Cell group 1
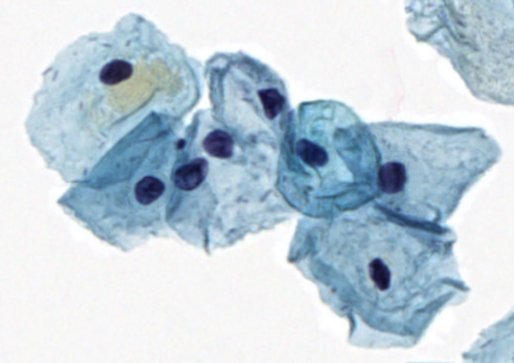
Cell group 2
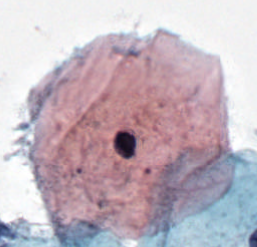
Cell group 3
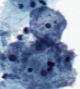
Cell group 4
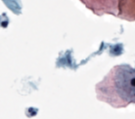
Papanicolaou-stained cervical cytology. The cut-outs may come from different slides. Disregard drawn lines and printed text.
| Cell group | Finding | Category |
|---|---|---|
| 1 | intermediate squamous cell(s) | normal cellular component |
| 2 | superficial squamous cell(s) | normal cellular component |
| 3 | Gardnerella vaginalis | organism |
| 4 | Trichomonas vaginalis | organism |